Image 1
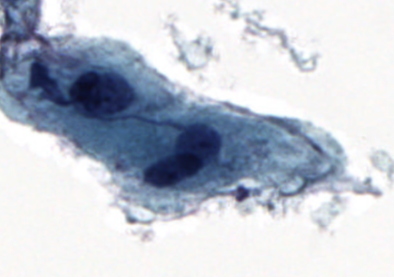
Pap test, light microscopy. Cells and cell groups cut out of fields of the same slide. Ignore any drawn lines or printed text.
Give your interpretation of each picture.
Intermediate squamous cell(s). Category: normal cellular component.
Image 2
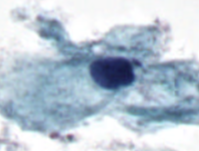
Interpretation: intermediate squamous cell(s).
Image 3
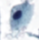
This shows intermediate squamous cell(s).
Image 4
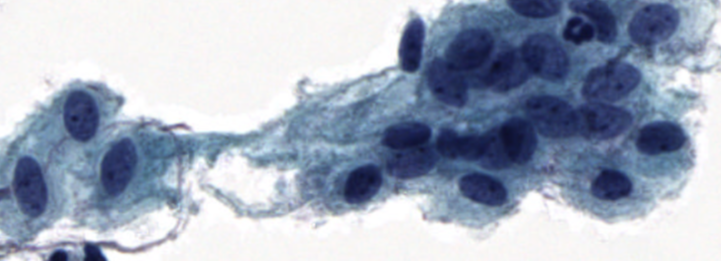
Parabasal cell(s). Category: normal cellular component.